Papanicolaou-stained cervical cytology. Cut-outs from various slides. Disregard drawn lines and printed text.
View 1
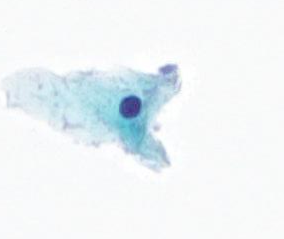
Read as intermediate squamous cell(s).
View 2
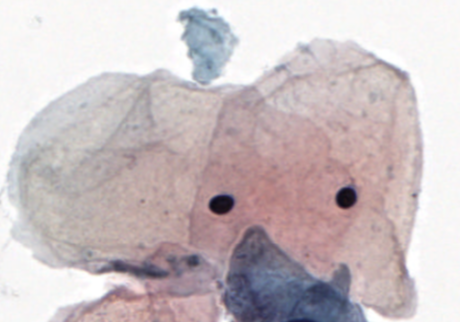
The finding here is superficial squamous cell(s).
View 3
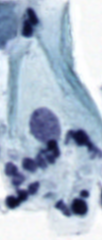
The finding here is intermediate squamous cell(s).
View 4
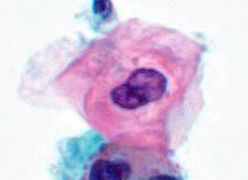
The finding here is low-grade squamous intraepithelial lesion (LSIL).
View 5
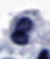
Neutrophil(s).
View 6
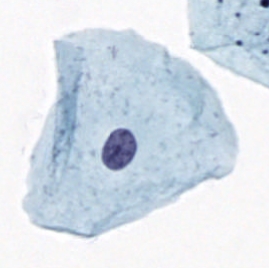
Intermediate squamous cell(s).